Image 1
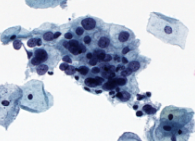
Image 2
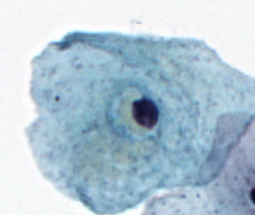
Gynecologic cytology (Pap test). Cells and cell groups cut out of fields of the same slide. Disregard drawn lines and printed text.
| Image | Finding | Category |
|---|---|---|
| 1 | LSIL | epithelial cell abnormality, squamous |
| 2 | superficial squamous cell(s) | normal cellular component |